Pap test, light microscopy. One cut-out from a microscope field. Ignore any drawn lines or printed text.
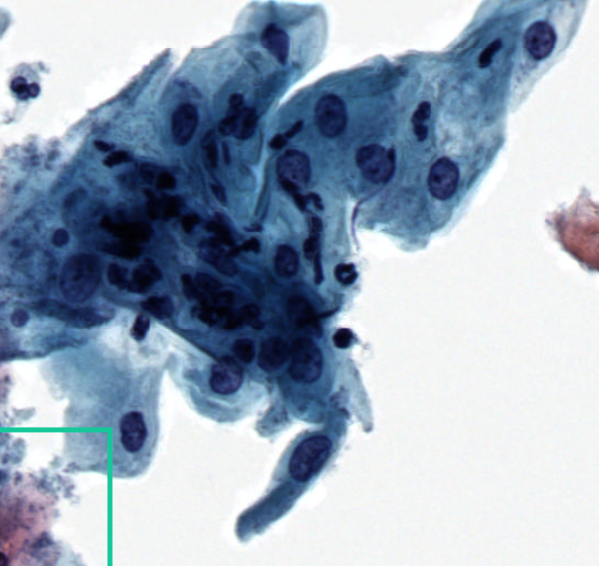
Squamous metaplasia.